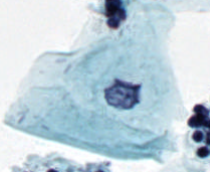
Gynecologic cytology (Pap test).
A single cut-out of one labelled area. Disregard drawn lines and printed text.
Finding: intermediate squamous cell(s)
Category: normal cellular component